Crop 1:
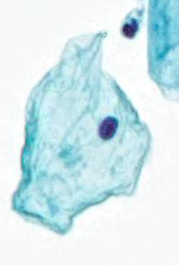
Cervical cytology, Papanicolaou stain.
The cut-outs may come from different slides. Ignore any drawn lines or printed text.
{"finding": "superficial squamous cell(s)", "category": "normal cellular component"}
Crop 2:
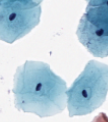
{"finding": "intermediate squamous cell(s)", "category": "normal cellular component"}
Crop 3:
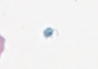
{"finding": "Trichomonas vaginalis", "category": "organism"}
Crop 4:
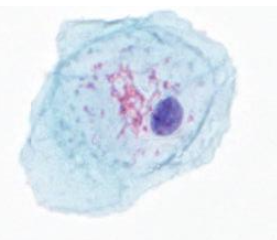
{"finding": "intermediate squamous cell(s)", "category": "normal cellular component"}
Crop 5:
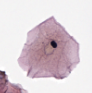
{"finding": "superficial squamous cell(s)", "category": "normal cellular component"}
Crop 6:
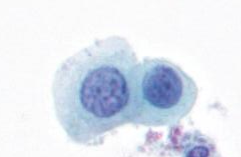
{"finding": "ASC-H", "category": "epithelial cell abnormality, squamous"}